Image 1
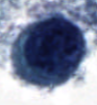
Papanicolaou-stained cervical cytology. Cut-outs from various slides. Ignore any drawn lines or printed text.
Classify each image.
Seen here: ASC-H (category: epithelial cell abnormality, squamous).
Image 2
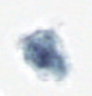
Trichomonas vaginalis.
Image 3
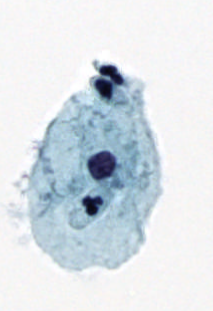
Intermediate squamous cell(s). Category: normal cellular component.
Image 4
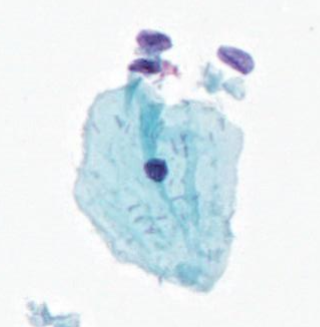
Read as intermediate squamous cell(s).
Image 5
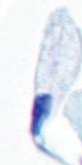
Endocervical cell(s).